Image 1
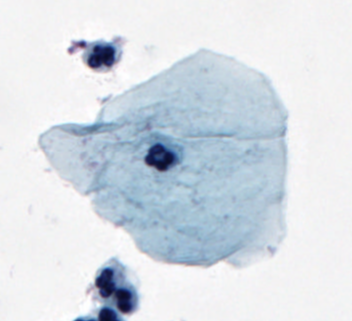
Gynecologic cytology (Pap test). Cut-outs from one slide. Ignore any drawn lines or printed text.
{"finding": "intermediate squamous cell(s)", "category": "normal cellular component"}
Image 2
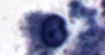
{"finding": "ASC-H", "category": "epithelial cell abnormality, squamous"}